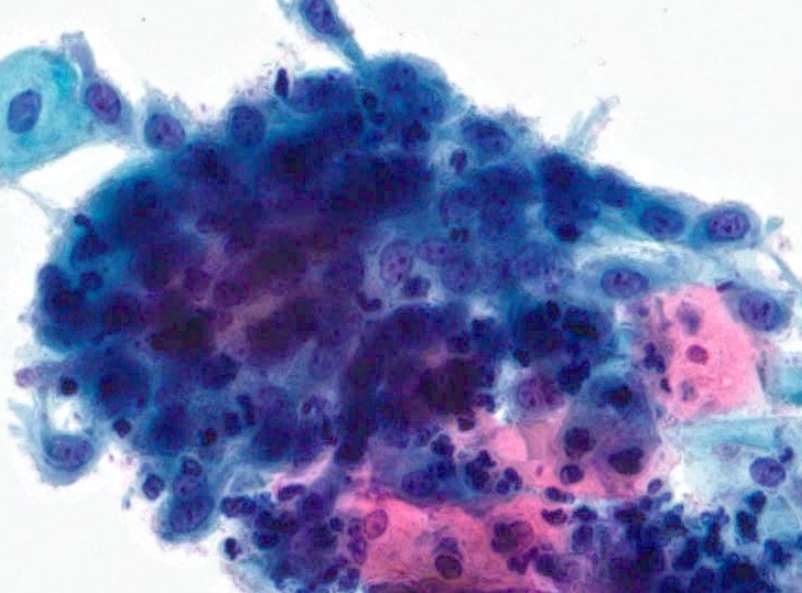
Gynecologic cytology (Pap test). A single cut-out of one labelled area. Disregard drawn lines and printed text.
Finding: endocervical cells with repair
Category: non-neoplastic finding